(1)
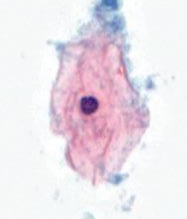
Papanicolaou-stained cervical cytology.
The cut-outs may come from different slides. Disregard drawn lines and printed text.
The finding here is superficial squamous cell(s).
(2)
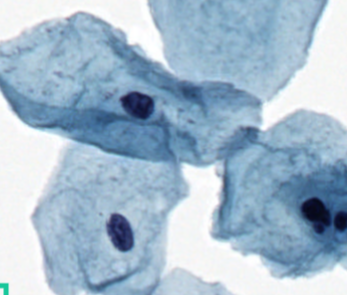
The finding here is intermediate squamous cell(s).
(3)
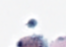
The finding here is Trichomonas vaginalis.
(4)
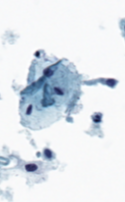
Superficial squamous cell(s).
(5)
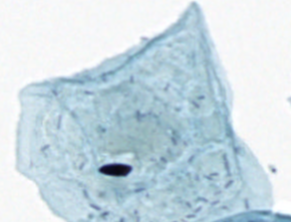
Superficial squamous cell(s).
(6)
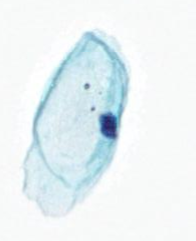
The finding here is intermediate squamous cell(s).
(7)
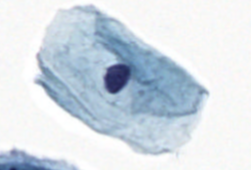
Intermediate squamous cell(s).
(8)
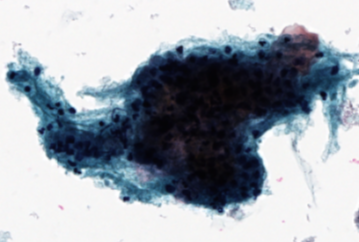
The finding here is neutrophil(s).